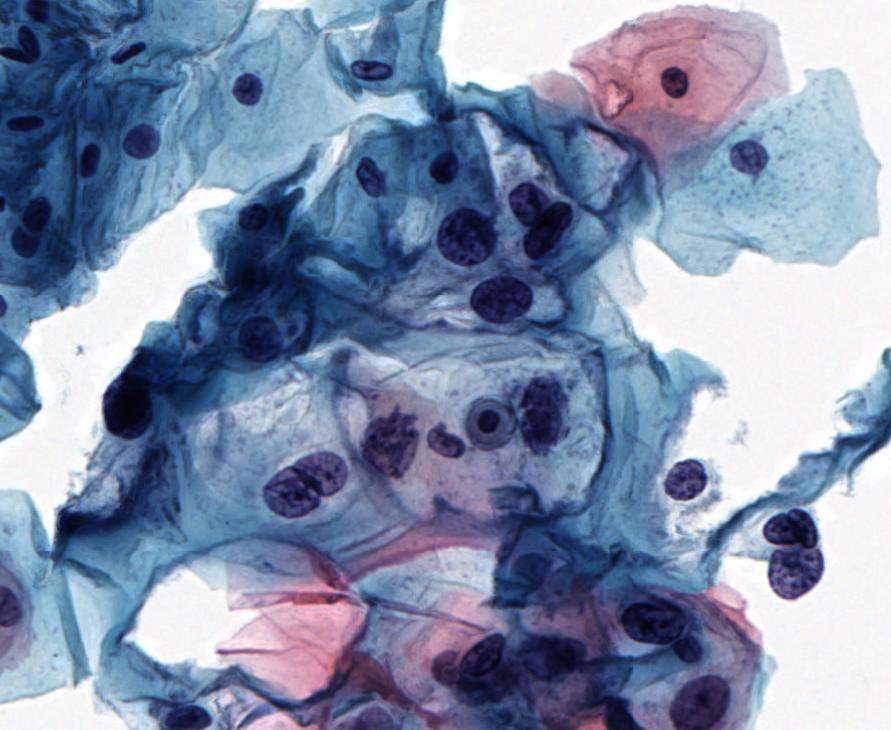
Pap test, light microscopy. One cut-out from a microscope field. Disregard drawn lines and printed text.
This shows LSIL.